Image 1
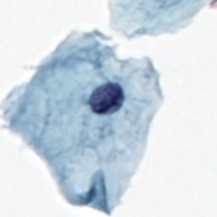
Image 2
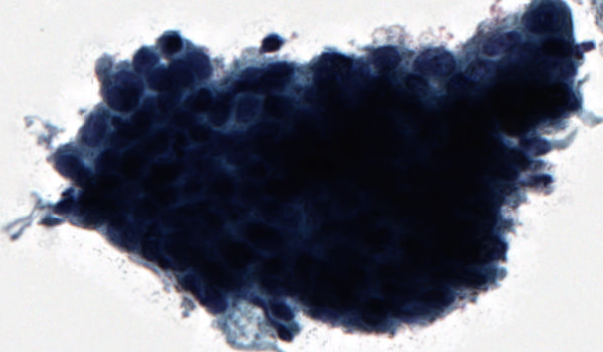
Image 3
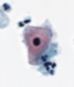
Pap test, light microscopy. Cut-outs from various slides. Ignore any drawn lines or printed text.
{"image_1": "intermediate squamous cell(s)", "image_2": "atypical glandular cells, NOS", "image_3": "superficial squamous cell(s)"}